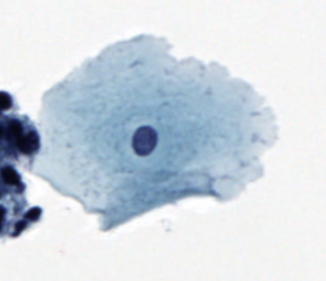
Papanicolaou-stained cervical cytology.
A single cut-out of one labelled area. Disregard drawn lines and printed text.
Seen here: intermediate squamous cell(s) (category: normal cellular component).